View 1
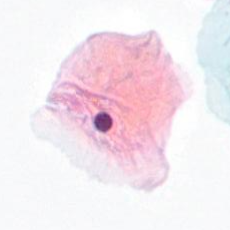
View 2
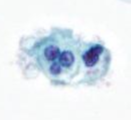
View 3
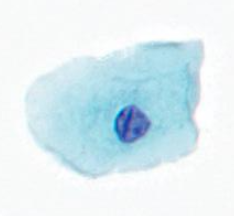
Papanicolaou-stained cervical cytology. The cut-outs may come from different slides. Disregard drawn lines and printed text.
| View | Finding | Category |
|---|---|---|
| 1 | superficial squamous cell(s) | normal cellular component |
| 2 | neutrophil(s) | - |
| 3 | intermediate squamous cell(s) | normal cellular component |